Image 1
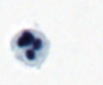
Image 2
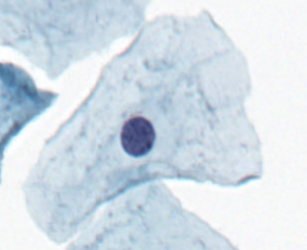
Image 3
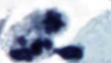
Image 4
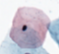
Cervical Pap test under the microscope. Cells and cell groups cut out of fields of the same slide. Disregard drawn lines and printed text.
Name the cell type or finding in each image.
Image 1: polymorphonuclear neutrophil(s)
Image 2: intermediate squamous cell(s)
Image 3: polymorphonuclear neutrophil(s)
Image 4: superficial squamous cell(s)